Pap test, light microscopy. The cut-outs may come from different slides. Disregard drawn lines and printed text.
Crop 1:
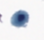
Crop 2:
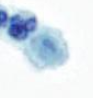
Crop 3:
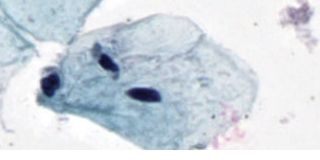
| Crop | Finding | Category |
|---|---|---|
| 1 | squamous metaplasia | non-neoplastic finding |
| 2 | Trichomonas vaginalis | organism |
| 3 | intermediate squamous cell(s) | normal cellular component |